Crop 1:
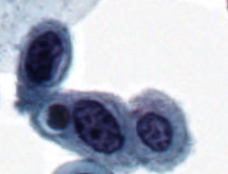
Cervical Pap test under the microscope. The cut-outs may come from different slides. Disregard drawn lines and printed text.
The finding here is HSIL.
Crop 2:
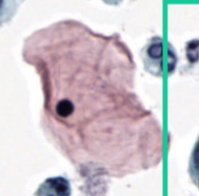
Superficial squamous cell(s). Category: normal cellular component.
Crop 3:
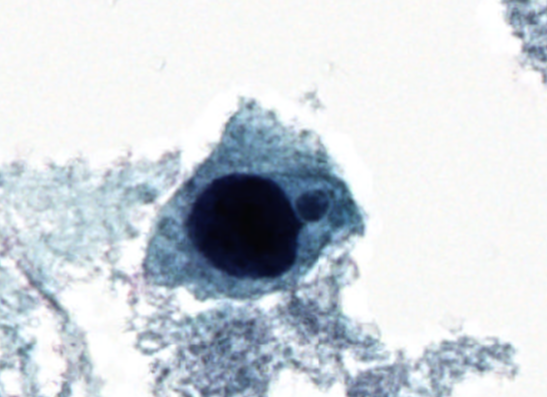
This shows atypical endocervical cells, not otherwise specified.